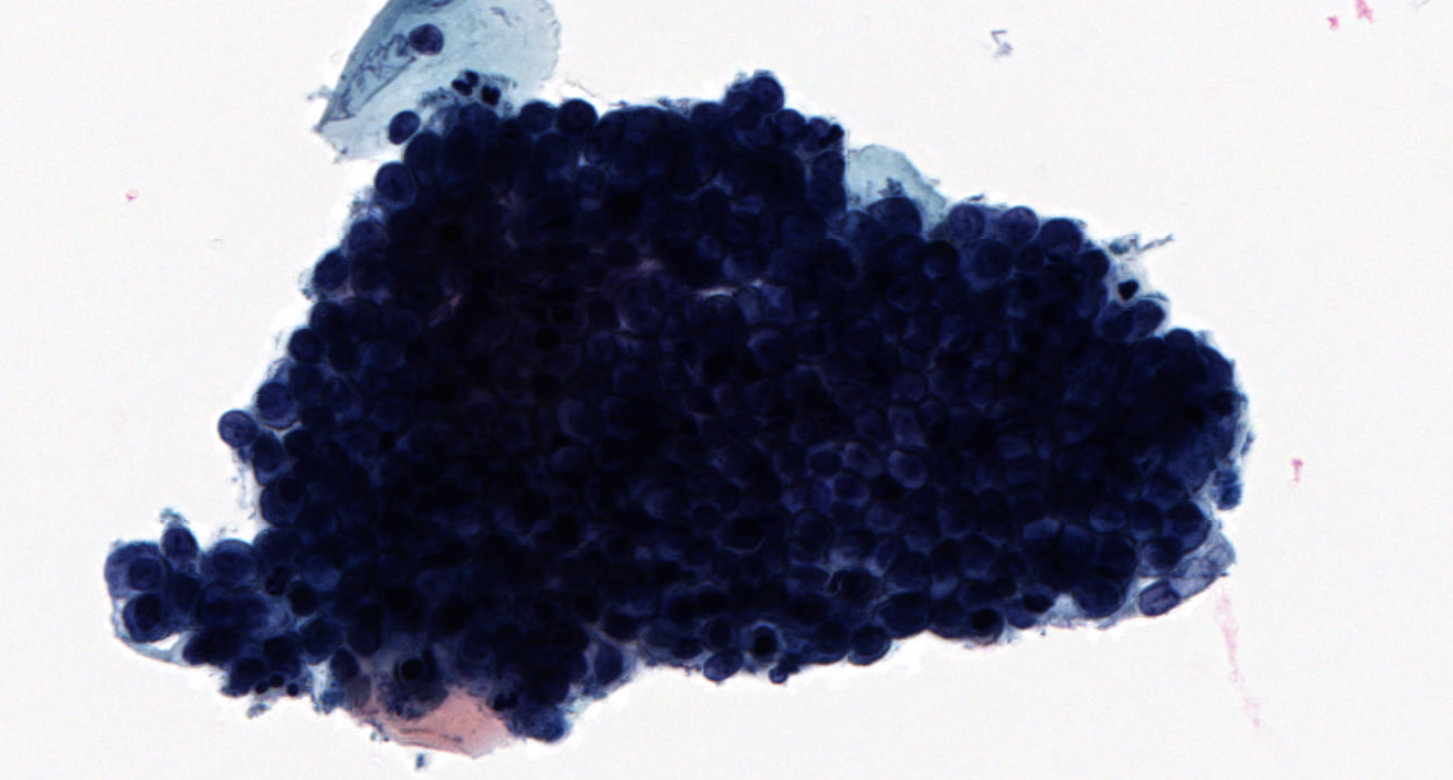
Pap test, light microscopy.
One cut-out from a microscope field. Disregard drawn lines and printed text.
{"finding": "endocervical cell(s)", "category": "normal cellular component"}